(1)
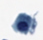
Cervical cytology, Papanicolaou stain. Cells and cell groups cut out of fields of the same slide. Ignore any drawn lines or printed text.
This shows parabasal cell(s).
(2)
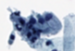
This shows endocervical cell(s).
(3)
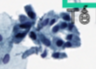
This shows endocervical cell(s).
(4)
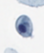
Parabasal cell(s). Category: normal cellular component.
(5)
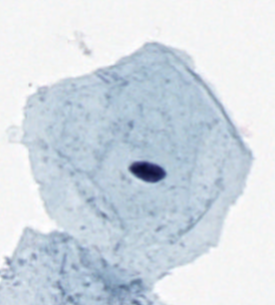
This shows superficial squamous cell(s).
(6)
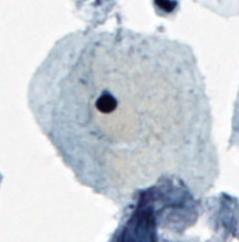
This shows superficial squamous cell(s).
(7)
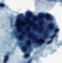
This shows parabasal cell(s).
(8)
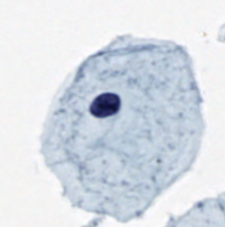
The finding here is superficial squamous cell(s).